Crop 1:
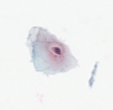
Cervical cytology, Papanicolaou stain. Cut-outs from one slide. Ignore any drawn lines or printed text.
The finding here is squamous cell(s) with repair.
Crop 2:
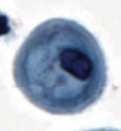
Interpretation: parabasal cell(s).
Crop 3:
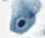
The finding here is parabasal cell(s).
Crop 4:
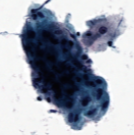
Atypical squamous cells of undetermined significance (ASC-US).
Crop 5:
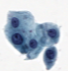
The finding here is squamous metaplasia.
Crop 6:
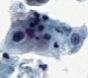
Squamous cell(s) with repair. Category: non-neoplastic finding.
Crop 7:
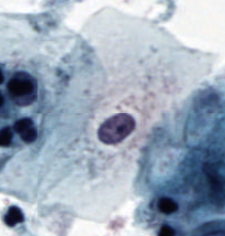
The finding here is intermediate squamous cell(s).
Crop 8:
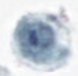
The finding here is Trichomonas vaginalis.